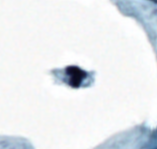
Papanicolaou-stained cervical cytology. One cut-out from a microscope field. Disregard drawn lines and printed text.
This shows neutrophil(s).